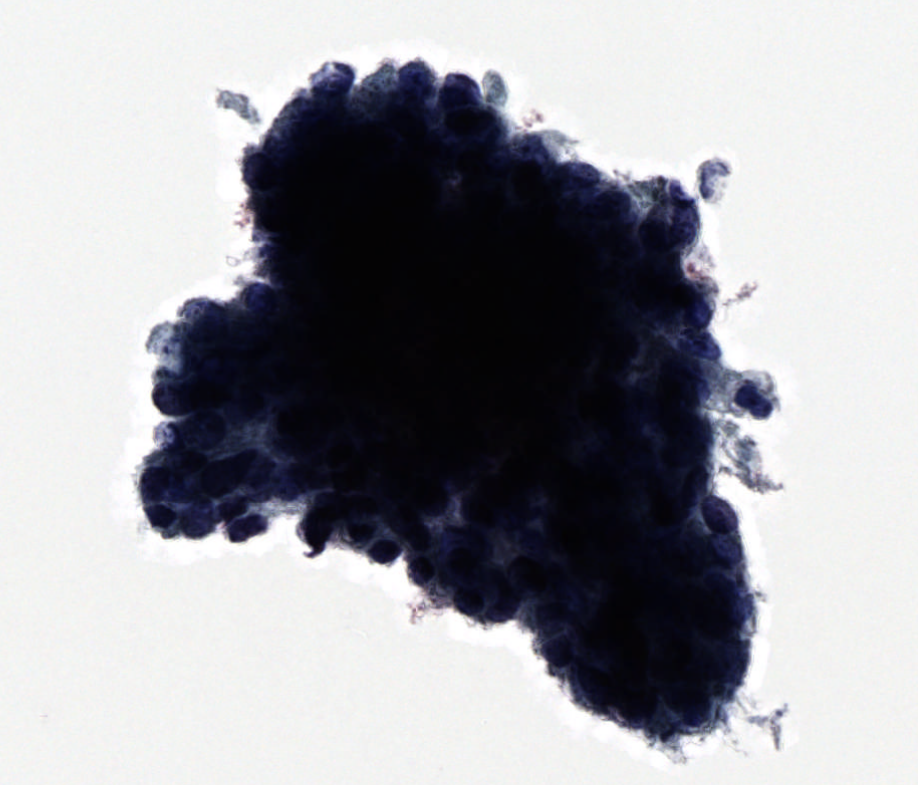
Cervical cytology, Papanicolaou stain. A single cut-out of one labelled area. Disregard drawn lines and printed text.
HSIL.